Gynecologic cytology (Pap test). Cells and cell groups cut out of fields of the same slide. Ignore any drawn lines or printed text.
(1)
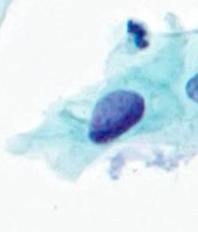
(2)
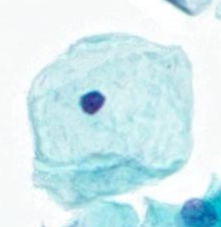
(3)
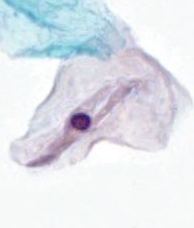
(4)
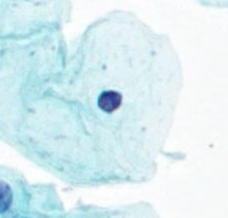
{"image_1": "LSIL", "image_2": "superficial squamous cell(s)", "image_3": "superficial squamous cell(s)", "image_4": "superficial squamous cell(s)"}